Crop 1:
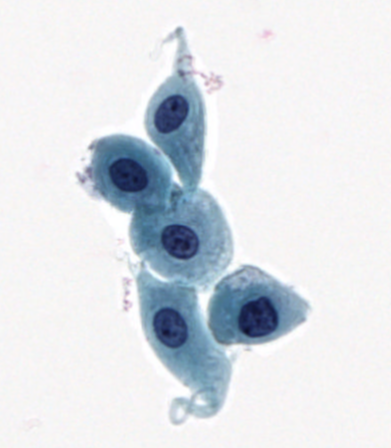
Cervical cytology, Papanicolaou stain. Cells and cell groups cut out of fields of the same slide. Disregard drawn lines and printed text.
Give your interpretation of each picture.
Read as squamous metaplasia.
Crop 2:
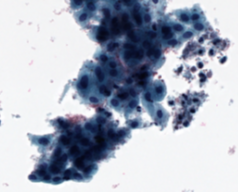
Parabasal cell(s). Category: normal cellular component.
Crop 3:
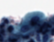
This shows parabasal cell(s).
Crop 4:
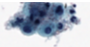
Interpretation: parabasal cell(s).
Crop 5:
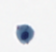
The finding here is parabasal cell(s).